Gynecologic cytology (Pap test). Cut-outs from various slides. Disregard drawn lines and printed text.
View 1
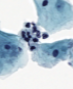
This shows neutrophil(s).
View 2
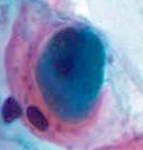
Interpretation: ASC-US.
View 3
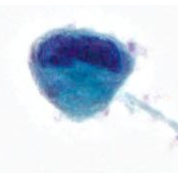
Seen here: squamous cell carcinoma (category: epithelial cell abnormality, squamous).
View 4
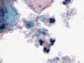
Seen here: Trichomonas vaginalis (category: organism).
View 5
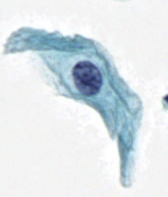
The finding here is intermediate squamous cell(s).